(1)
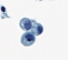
Cervical cytology, Papanicolaou stain.
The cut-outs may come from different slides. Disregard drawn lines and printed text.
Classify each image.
Parabasal cell(s). Category: normal cellular component.
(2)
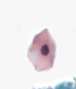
Seen here: keratotic change (category: non-neoplastic finding).
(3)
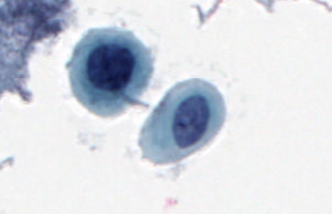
Read as atypical squamous cells, cannot exclude HSIL (ASC-H).
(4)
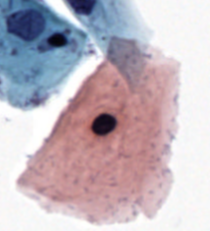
The finding here is superficial squamous cell(s).
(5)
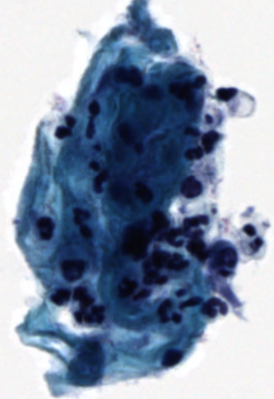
Interpretation: polymorphonuclear neutrophil(s).
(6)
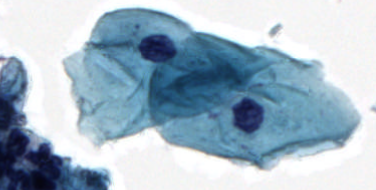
The finding here is intermediate squamous cell(s).
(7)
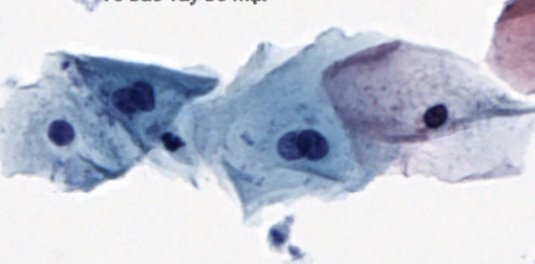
Superficial squamous cell(s).
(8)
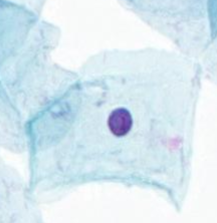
Read as atypical squamous cells of undetermined significance (ASC-US).